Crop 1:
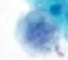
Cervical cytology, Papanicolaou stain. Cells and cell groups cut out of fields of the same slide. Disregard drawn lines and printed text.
{"finding": "Trichomonas vaginalis", "category": "organism"}
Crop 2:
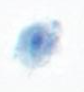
{"finding": "Trichomonas vaginalis", "category": "organism"}
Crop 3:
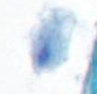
{"finding": "Trichomonas vaginalis", "category": "organism"}
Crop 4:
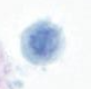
{"finding": "Trichomonas vaginalis", "category": "organism"}
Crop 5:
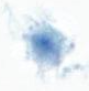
{"finding": "Trichomonas vaginalis", "category": "organism"}